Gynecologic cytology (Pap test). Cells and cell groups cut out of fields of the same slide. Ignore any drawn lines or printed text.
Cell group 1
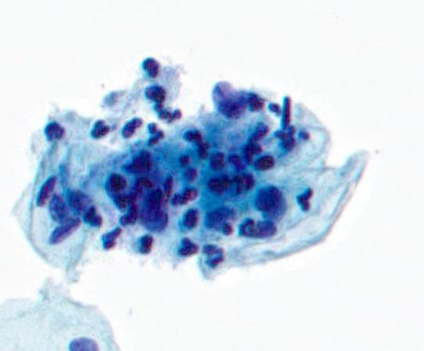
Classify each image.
Read as polymorphonuclear neutrophil(s).
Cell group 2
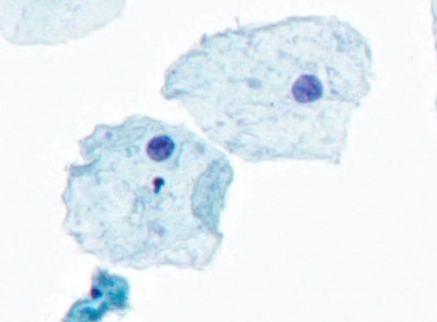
This shows intermediate squamous cell(s).
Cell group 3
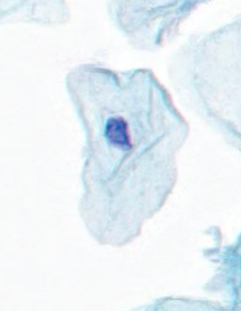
The finding here is intermediate squamous cell(s).
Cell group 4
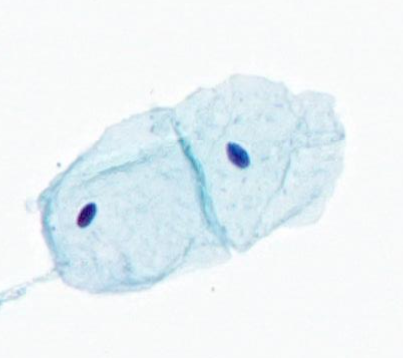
Superficial squamous cell(s). Category: normal cellular component.